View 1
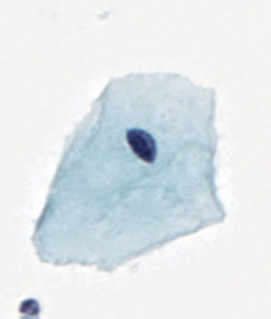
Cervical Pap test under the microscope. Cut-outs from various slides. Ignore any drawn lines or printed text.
Finding: intermediate squamous cell(s)
Category: normal cellular component
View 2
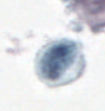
Finding: Trichomonas vaginalis
Category: organism
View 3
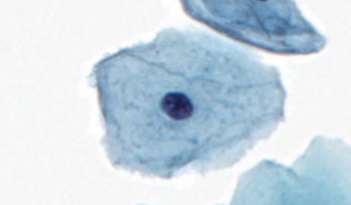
Finding: intermediate squamous cell(s)
Category: normal cellular component
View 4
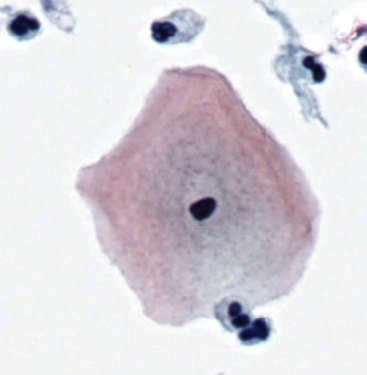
Finding: superficial squamous cell(s)
Category: normal cellular component
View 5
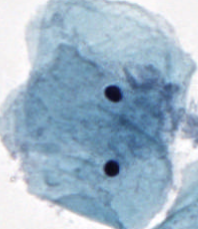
Finding: superficial squamous cell(s)
Category: normal cellular component
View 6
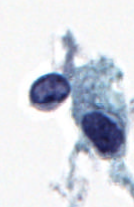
Finding: low-grade squamous intraepithelial lesion (LSIL)
Category: epithelial cell abnormality, squamous
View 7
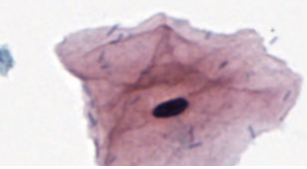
Finding: superficial squamous cell(s)
Category: normal cellular component
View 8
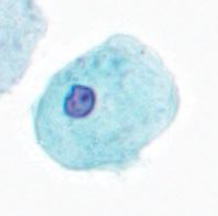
Finding: atypical squamous cells of undetermined significance (ASC-US)
Category: epithelial cell abnormality, squamous